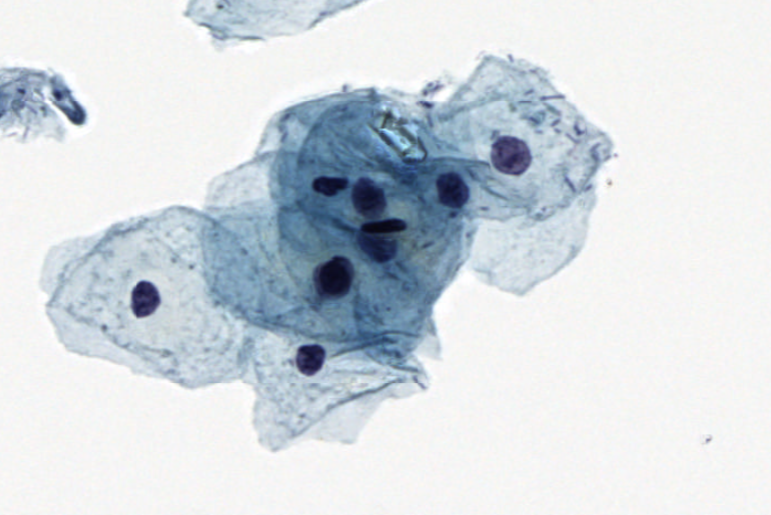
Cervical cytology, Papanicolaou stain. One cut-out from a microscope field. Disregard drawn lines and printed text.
Seen here: intermediate squamous cell(s) (category: normal cellular component).